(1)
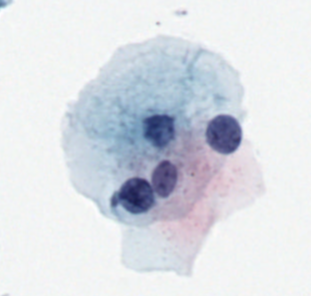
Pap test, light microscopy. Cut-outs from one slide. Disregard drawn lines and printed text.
Read as intermediate squamous cell(s).
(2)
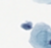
Read as Trichomonas vaginalis.
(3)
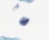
Seen here: Trichomonas vaginalis (category: organism).